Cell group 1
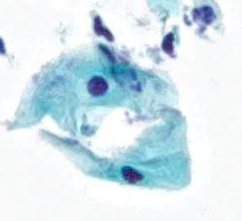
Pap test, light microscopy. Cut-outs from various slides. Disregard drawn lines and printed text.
Finding: superficial squamous cell(s)
Category: normal cellular component
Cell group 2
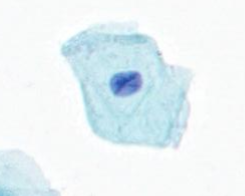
Finding: intermediate squamous cell(s)
Category: normal cellular component
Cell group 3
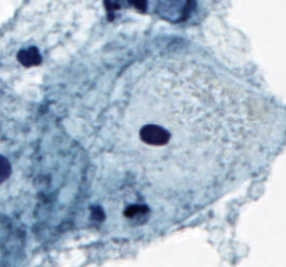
Finding: superficial squamous cell(s)
Category: normal cellular component
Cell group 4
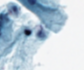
Finding: Trichomonas vaginalis
Category: organism
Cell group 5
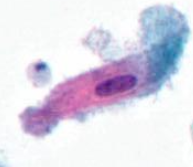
Finding: keratotic change
Category: non-neoplastic finding